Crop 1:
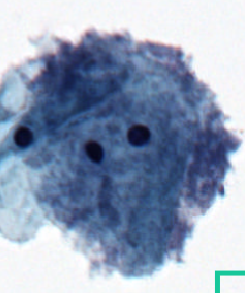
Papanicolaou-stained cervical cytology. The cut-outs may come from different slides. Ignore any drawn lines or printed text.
The finding here is Gardnerella vaginalis.
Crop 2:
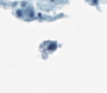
Trichomonas vaginalis.